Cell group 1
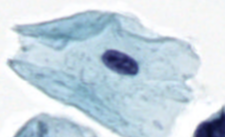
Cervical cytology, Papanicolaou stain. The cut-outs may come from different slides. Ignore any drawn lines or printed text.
Finding: intermediate squamous cell(s)
Category: normal cellular component
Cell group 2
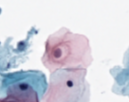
Finding: squamous cell(s) with a perinuclear halo